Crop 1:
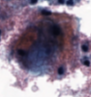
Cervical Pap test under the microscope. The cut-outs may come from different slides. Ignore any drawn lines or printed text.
Read as shift in flora suggestive of bacterial vaginosis.
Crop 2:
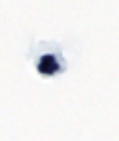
The finding here is polymorphonuclear neutrophil(s).
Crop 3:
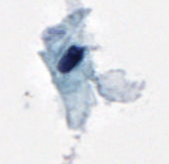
Interpretation: intermediate squamous cell(s).
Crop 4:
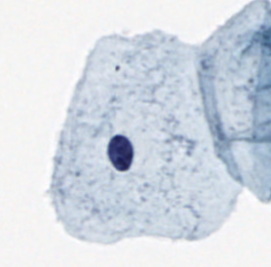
Superficial squamous cell(s).
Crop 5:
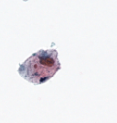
Seen here: keratotic change (category: non-neoplastic finding).
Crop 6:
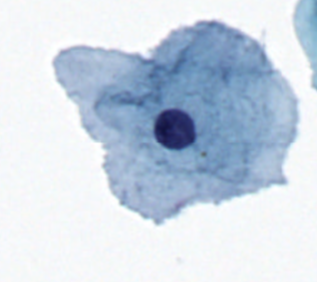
The finding here is intermediate squamous cell(s).